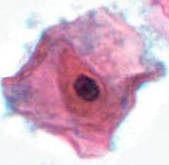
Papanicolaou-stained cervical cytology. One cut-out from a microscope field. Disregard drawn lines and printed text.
ASC-US. Category: epithelial cell abnormality, squamous.